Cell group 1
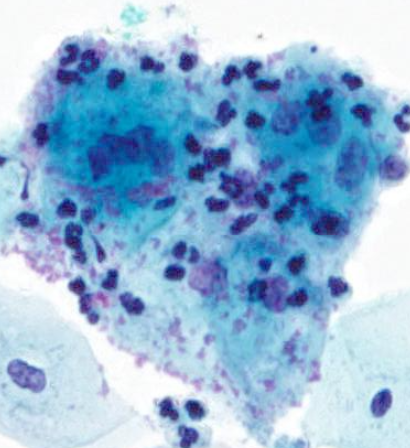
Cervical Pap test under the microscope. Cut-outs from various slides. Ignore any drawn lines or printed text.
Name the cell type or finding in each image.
Gardnerella vaginalis (shift in flora suggestive of bacterial vaginosis). Category: organism.
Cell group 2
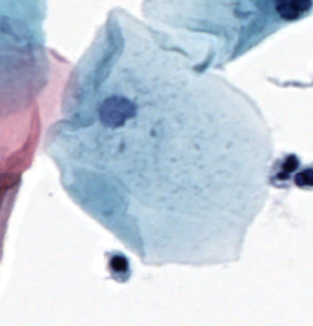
This shows intermediate squamous cell(s).
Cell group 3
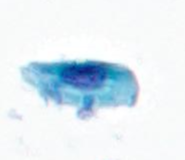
Read as squamous metaplasia.
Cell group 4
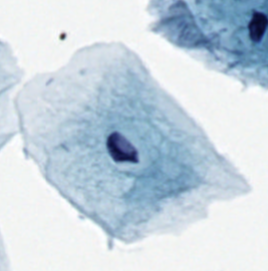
Superficial squamous cell(s). Category: normal cellular component.
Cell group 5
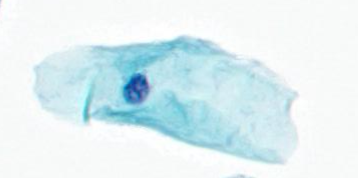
Intermediate squamous cell(s). Category: normal cellular component.